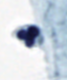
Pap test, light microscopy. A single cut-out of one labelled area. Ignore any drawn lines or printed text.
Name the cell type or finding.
Interpretation: neutrophil(s).